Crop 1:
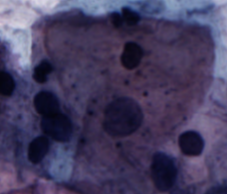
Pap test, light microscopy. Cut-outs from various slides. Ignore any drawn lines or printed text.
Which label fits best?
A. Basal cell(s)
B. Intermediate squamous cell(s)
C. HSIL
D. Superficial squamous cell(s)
D. Superficial squamous cell(s)
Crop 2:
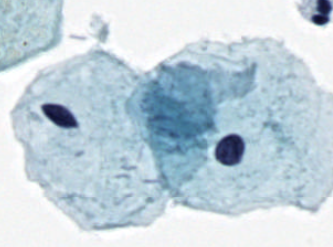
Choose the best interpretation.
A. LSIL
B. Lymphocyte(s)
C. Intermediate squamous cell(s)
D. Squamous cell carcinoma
C. Intermediate squamous cell(s)